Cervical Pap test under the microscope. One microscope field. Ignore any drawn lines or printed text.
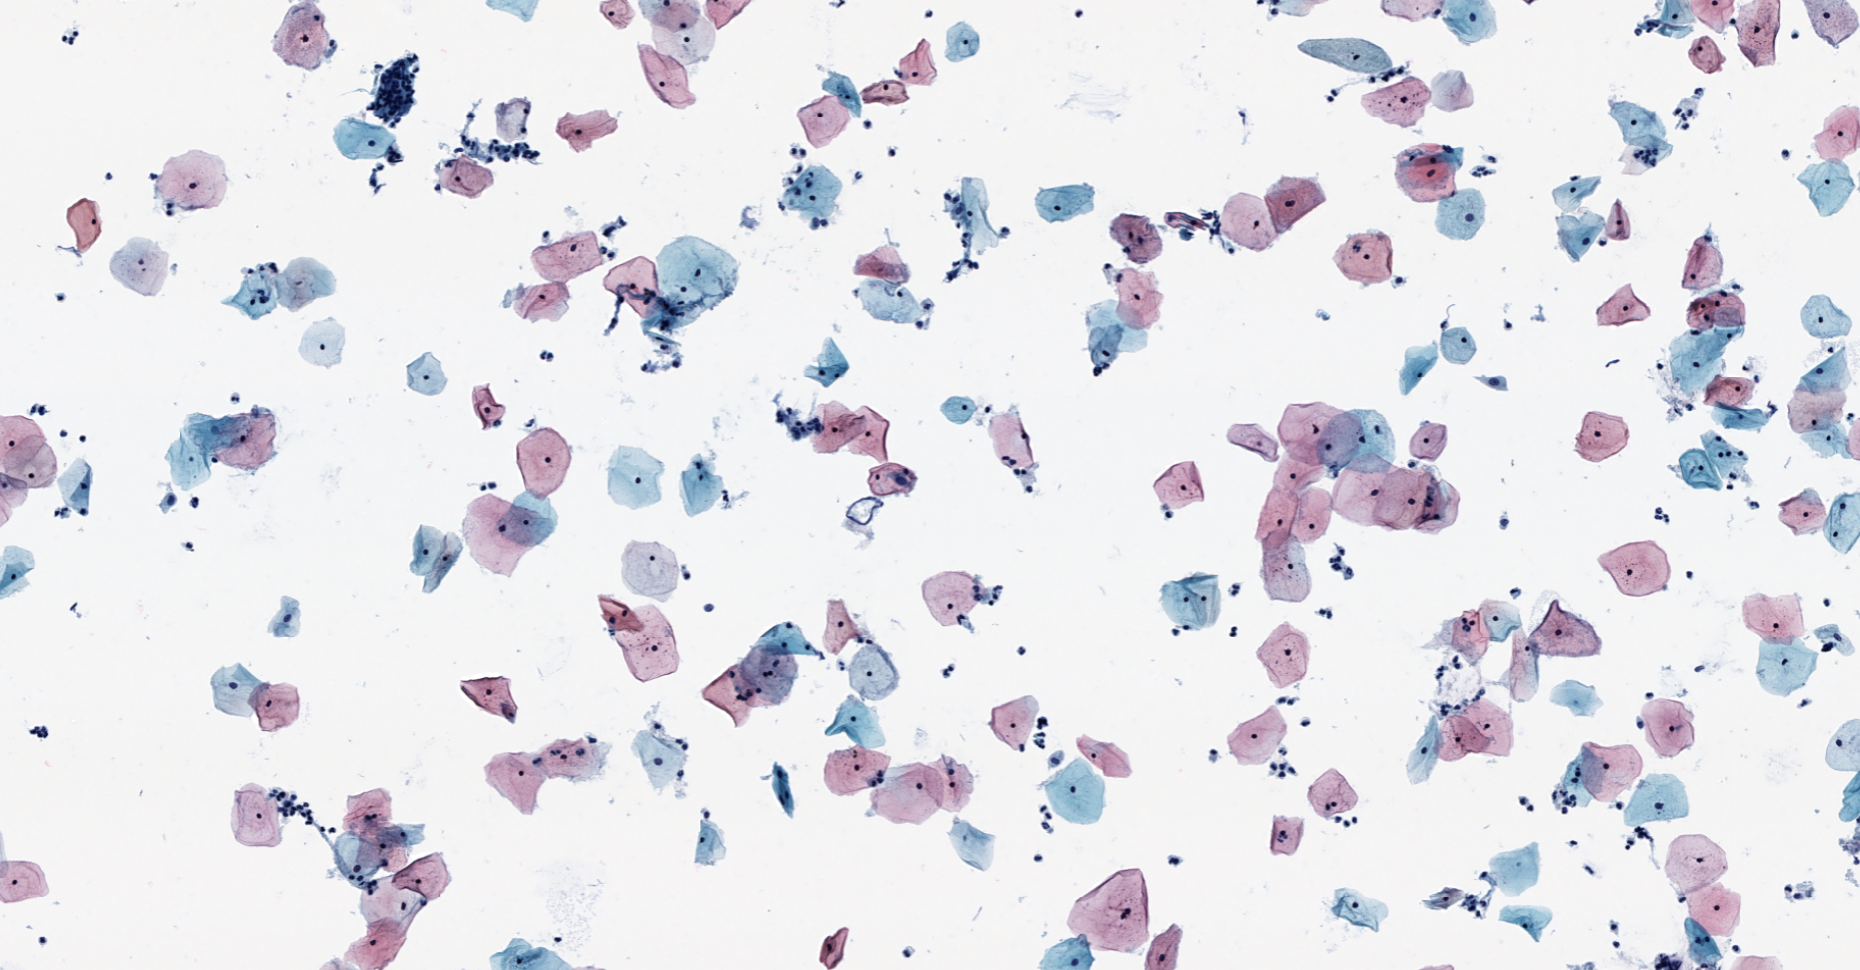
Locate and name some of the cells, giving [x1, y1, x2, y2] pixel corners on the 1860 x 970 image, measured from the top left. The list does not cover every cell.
- [874, 455, 932, 518]: endocervical glandular cell(s)